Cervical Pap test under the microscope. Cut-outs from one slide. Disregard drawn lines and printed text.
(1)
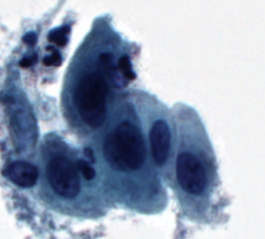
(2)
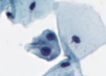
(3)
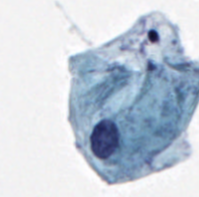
Image 1: atypical squamous cells of undetermined significance (ASC-US)
Image 2: squamous metaplasia
Image 3: intermediate squamous cell(s)